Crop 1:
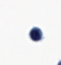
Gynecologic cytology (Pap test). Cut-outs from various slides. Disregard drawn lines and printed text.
ASC-H. Category: epithelial cell abnormality, squamous.
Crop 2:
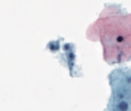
This shows Trichomonas vaginalis.